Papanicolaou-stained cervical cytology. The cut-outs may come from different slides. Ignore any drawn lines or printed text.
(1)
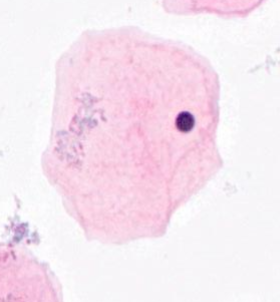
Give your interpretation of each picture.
Read as superficial squamous cell(s).
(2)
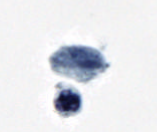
Read as Trichomonas vaginalis.
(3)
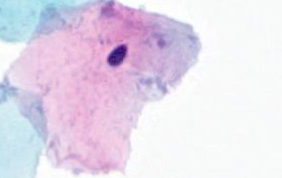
This shows superficial squamous cell(s).
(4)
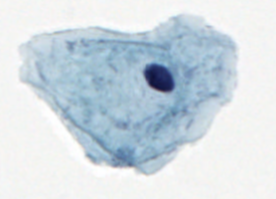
Read as intermediate squamous cell(s).
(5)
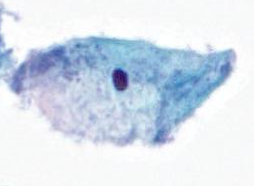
Gardnerella vaginalis.
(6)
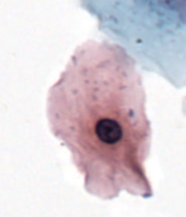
Interpretation: superficial squamous cell(s).